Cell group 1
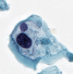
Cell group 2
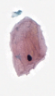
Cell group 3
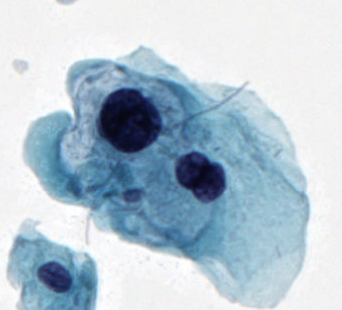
Pap test, light microscopy.
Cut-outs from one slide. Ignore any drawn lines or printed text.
{"cell_group_1": "LSIL", "cell_group_2": "superficial squamous cell(s)", "cell_group_3": "LSIL"}